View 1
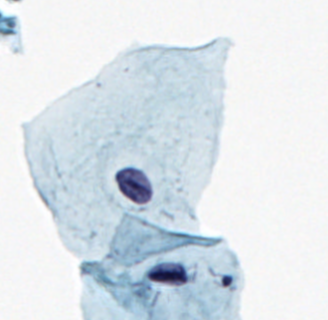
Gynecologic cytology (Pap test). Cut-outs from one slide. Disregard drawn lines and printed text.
Read as intermediate squamous cell(s).
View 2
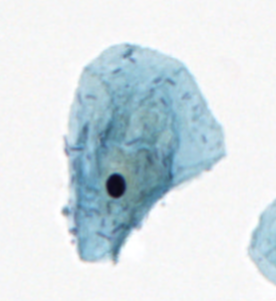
Seen here: superficial squamous cell(s) (category: normal cellular component).
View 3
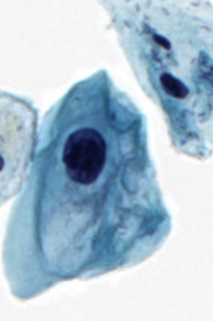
This shows ASC-US.
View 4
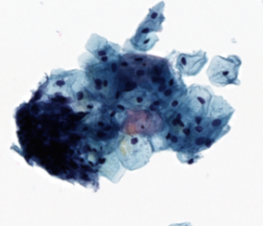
ASC-US.
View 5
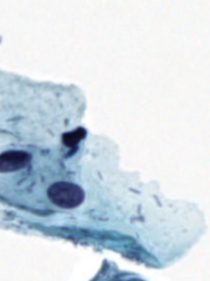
The finding here is intermediate squamous cell(s).
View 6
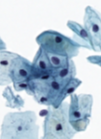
ASC-US.